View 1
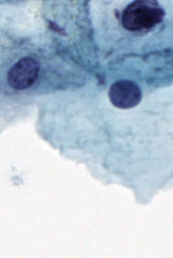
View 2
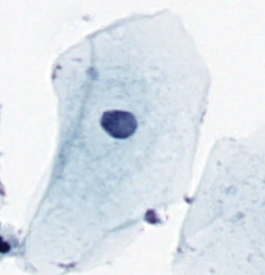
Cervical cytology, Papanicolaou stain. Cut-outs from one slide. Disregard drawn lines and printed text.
View 1: intermediate squamous cell(s)
View 2: intermediate squamous cell(s)